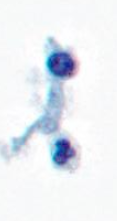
Gynecologic cytology (Pap test).
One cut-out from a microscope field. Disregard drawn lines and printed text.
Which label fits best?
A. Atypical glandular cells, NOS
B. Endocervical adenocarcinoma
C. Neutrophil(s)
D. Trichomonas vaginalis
C. Neutrophil(s)